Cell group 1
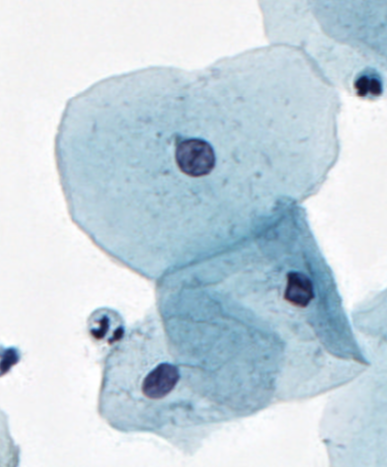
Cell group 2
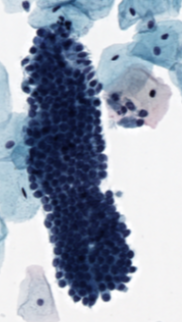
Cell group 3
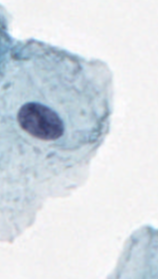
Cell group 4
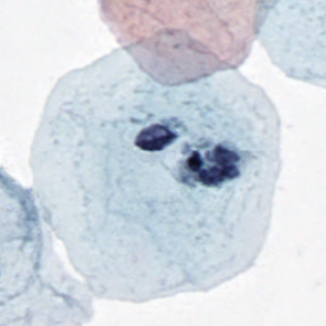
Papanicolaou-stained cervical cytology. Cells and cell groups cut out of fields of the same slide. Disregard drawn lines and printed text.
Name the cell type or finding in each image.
Cell group 1: intermediate squamous cell(s)
Cell group 2: endocervical cell(s)
Cell group 3: intermediate squamous cell(s)
Cell group 4: intermediate squamous cell(s)